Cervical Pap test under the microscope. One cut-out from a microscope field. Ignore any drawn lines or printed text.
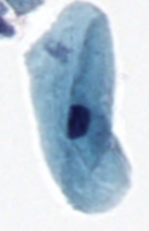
Seen here: intermediate squamous cell(s) (category: normal cellular component).